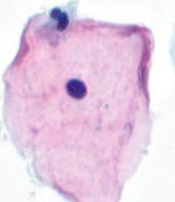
Gynecologic cytology (Pap test).
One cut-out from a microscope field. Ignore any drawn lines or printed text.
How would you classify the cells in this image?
Superficial squamous cell(s).